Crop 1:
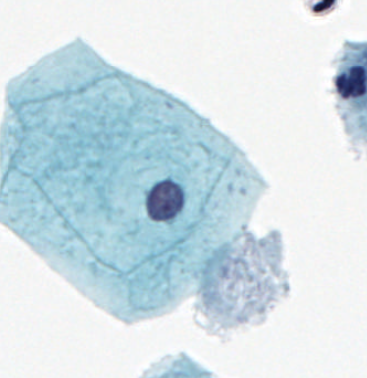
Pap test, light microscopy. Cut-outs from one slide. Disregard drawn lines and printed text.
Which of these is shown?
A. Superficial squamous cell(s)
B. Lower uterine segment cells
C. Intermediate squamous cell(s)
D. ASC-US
C. Intermediate squamous cell(s)
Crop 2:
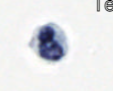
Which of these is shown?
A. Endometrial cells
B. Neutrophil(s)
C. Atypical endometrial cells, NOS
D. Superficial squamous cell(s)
B. Neutrophil(s)
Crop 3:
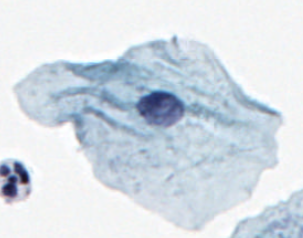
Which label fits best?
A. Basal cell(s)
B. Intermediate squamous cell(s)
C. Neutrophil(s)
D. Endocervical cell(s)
B. Intermediate squamous cell(s)